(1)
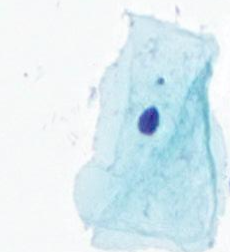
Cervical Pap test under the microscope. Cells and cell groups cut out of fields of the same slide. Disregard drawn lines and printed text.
Finding: superficial squamous cell(s)
Category: normal cellular component
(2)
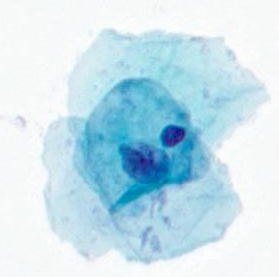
Finding: intermediate squamous cell(s)
Category: normal cellular component
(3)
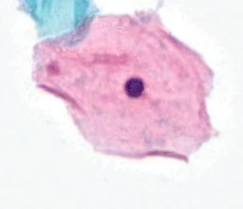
Finding: superficial squamous cell(s)
Category: normal cellular component
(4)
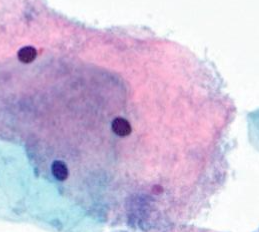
Finding: superficial squamous cell(s)
Category: normal cellular component
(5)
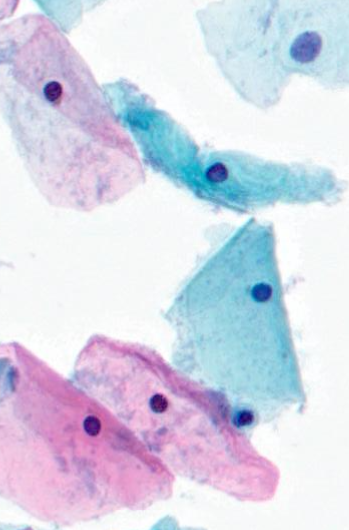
Finding: superficial squamous cell(s)
Category: normal cellular component
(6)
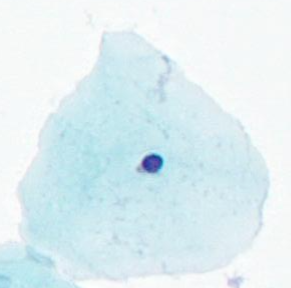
Finding: superficial squamous cell(s)
Category: normal cellular component
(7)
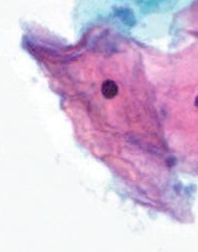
Finding: superficial squamous cell(s)
Category: normal cellular component
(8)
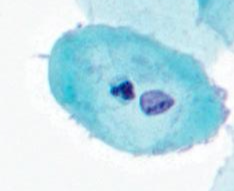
Finding: intermediate squamous cell(s)
Category: normal cellular component